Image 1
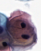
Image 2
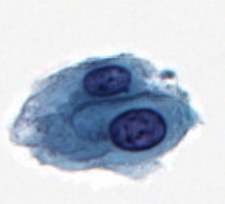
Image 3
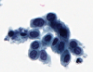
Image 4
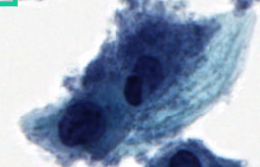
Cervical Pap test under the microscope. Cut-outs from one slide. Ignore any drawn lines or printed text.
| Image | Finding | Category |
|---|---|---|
| 1 | superficial squamous cell(s) | normal cellular component |
| 2 | low-grade squamous intraepithelial lesion (LSIL) | epithelial cell abnormality, squamous |
| 3 | high-grade squamous intraepithelial lesion (HSIL) | epithelial cell abnormality, squamous |
| 4 | high-grade squamous intraepithelial lesion (HSIL) | epithelial cell abnormality, squamous |